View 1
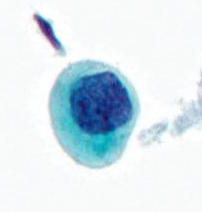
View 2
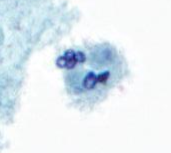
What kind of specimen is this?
Cervical cytology, Papanicolaou stain.
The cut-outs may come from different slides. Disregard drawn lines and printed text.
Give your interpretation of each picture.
View 1: high-grade squamous intraepithelial lesion (HSIL)
View 2: Trichomonas vaginalis